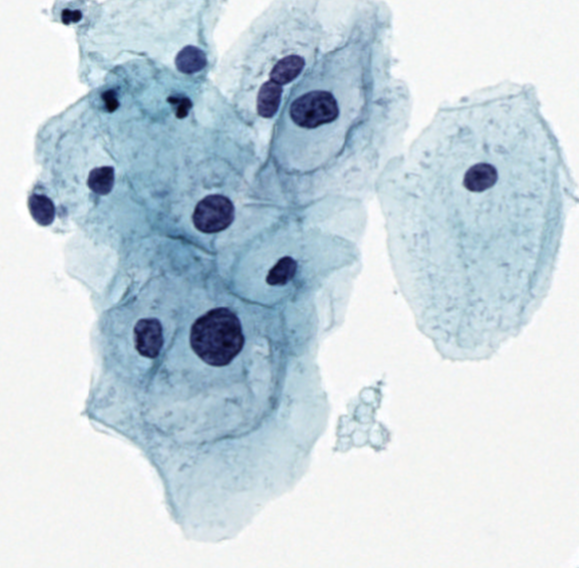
Gynecologic cytology (Pap test).
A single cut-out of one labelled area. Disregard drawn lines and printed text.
Seen here: intermediate squamous cell(s) (category: normal cellular component).